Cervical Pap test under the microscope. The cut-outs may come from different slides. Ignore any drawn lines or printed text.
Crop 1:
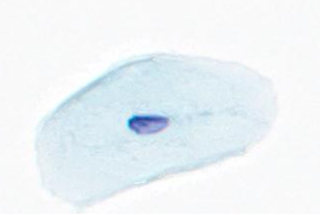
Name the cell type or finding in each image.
Read as intermediate squamous cell(s).
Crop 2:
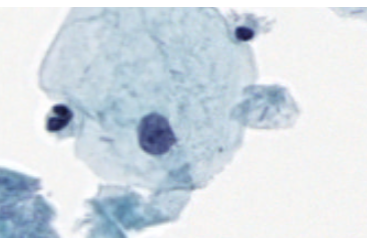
Seen here: intermediate squamous cell(s) (category: normal cellular component).
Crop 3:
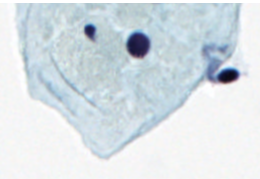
Read as superficial squamous cell(s).
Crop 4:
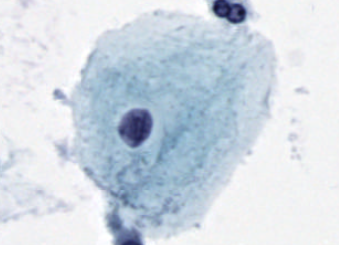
Interpretation: intermediate squamous cell(s).
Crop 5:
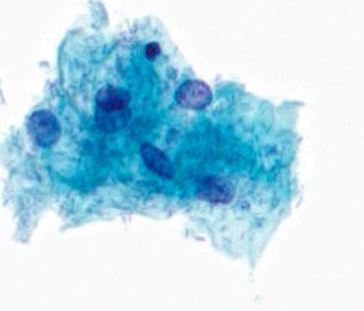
Gardnerella vaginalis (shift in flora suggestive of bacterial vaginosis).